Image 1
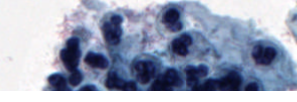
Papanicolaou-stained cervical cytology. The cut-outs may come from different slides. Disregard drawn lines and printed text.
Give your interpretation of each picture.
The finding here is polymorphonuclear neutrophil(s).
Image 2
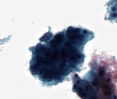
Seen here: high-grade squamous intraepithelial lesion (HSIL) (category: epithelial cell abnormality, squamous).